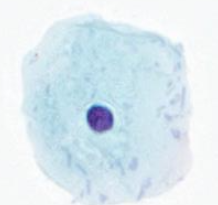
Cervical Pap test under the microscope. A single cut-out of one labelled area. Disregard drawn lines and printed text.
Seen here: intermediate squamous cell(s) (category: normal cellular component).